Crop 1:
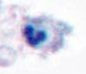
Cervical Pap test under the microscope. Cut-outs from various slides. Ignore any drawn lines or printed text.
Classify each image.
The finding here is polymorphonuclear neutrophil(s).
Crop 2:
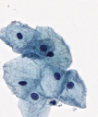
Intermediate squamous cell(s). Category: normal cellular component.
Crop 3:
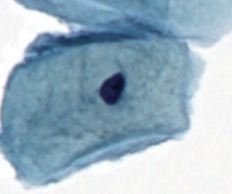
Intermediate squamous cell(s).
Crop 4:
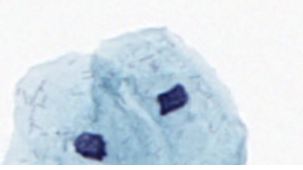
Interpretation: intermediate squamous cell(s).
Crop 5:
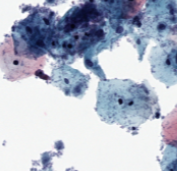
This shows Gardnerella vaginalis.
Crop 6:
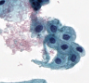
Seen here: squamous metaplasia (category: non-neoplastic finding).
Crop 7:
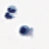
Read as polymorphonuclear neutrophil(s).
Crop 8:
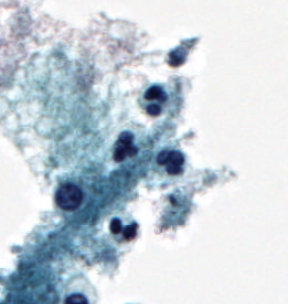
Read as polymorphonuclear neutrophil(s).